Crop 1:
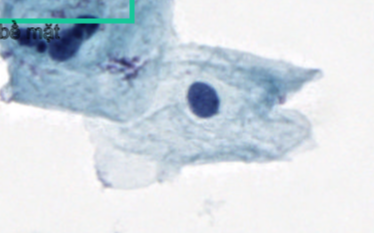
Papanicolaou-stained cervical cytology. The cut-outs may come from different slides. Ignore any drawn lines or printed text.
{"finding": "intermediate squamous cell(s)", "category": "normal cellular component"}
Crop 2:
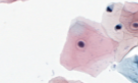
{"finding": "superficial squamous cell(s)", "category": "normal cellular component"}
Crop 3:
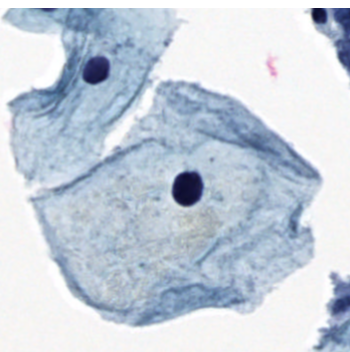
{"finding": "intermediate squamous cell(s)", "category": "normal cellular component"}
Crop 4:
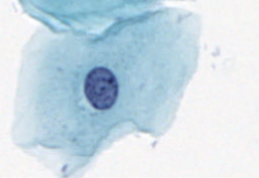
{"finding": "intermediate squamous cell(s)", "category": "normal cellular component"}
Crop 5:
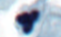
{"finding": "neutrophil(s)"}
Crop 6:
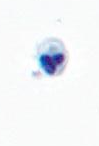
{"finding": "neutrophil(s)"}
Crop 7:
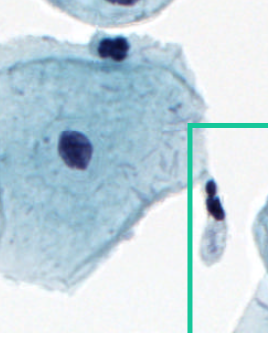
{"finding": "intermediate squamous cell(s)", "category": "normal cellular component"}
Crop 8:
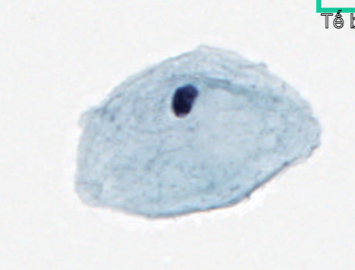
{"finding": "superficial squamous cell(s)", "category": "normal cellular component"}